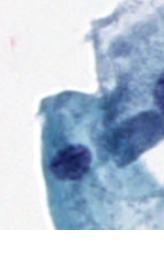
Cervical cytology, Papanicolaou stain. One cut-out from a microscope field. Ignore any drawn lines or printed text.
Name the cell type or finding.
Interpretation: intermediate squamous cell(s).